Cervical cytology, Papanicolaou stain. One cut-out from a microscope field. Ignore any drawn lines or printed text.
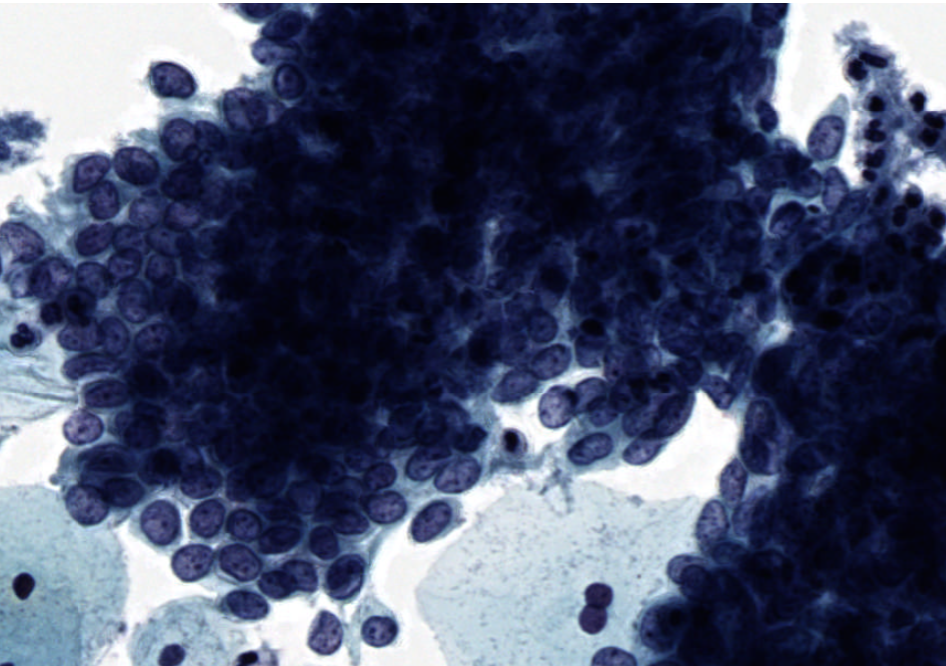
Finding: HSIL
Category: epithelial cell abnormality, squamous